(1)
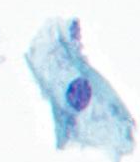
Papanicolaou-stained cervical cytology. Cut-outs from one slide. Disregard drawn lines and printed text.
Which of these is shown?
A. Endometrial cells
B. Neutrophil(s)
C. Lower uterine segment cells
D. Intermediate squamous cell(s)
D. Intermediate squamous cell(s)
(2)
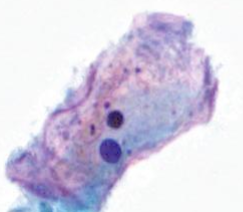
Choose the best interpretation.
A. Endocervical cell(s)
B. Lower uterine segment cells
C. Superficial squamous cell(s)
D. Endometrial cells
C. Superficial squamous cell(s)
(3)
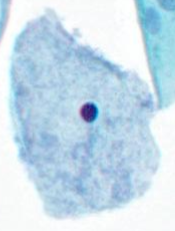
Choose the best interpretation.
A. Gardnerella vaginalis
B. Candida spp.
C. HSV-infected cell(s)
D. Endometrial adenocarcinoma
A. Gardnerella vaginalis